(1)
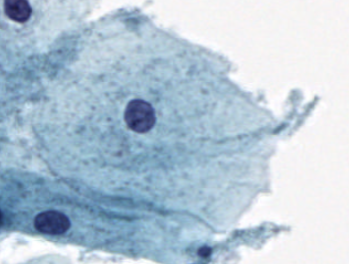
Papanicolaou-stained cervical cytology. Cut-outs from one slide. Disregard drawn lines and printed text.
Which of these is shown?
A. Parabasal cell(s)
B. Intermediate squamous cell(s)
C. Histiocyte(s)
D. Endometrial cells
B. Intermediate squamous cell(s)
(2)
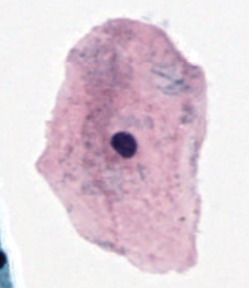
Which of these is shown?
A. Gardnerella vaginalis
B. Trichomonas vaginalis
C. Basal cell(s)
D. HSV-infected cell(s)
A. Gardnerella vaginalis